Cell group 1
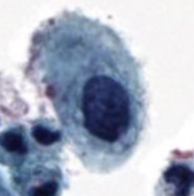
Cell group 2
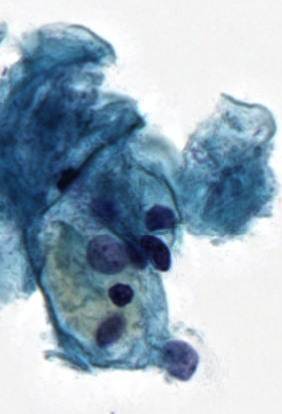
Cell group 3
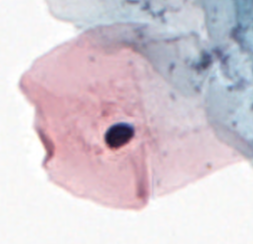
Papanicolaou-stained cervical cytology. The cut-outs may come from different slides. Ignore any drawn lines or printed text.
Cell group 1: ASC-H
Cell group 2: LSIL
Cell group 3: superficial squamous cell(s)